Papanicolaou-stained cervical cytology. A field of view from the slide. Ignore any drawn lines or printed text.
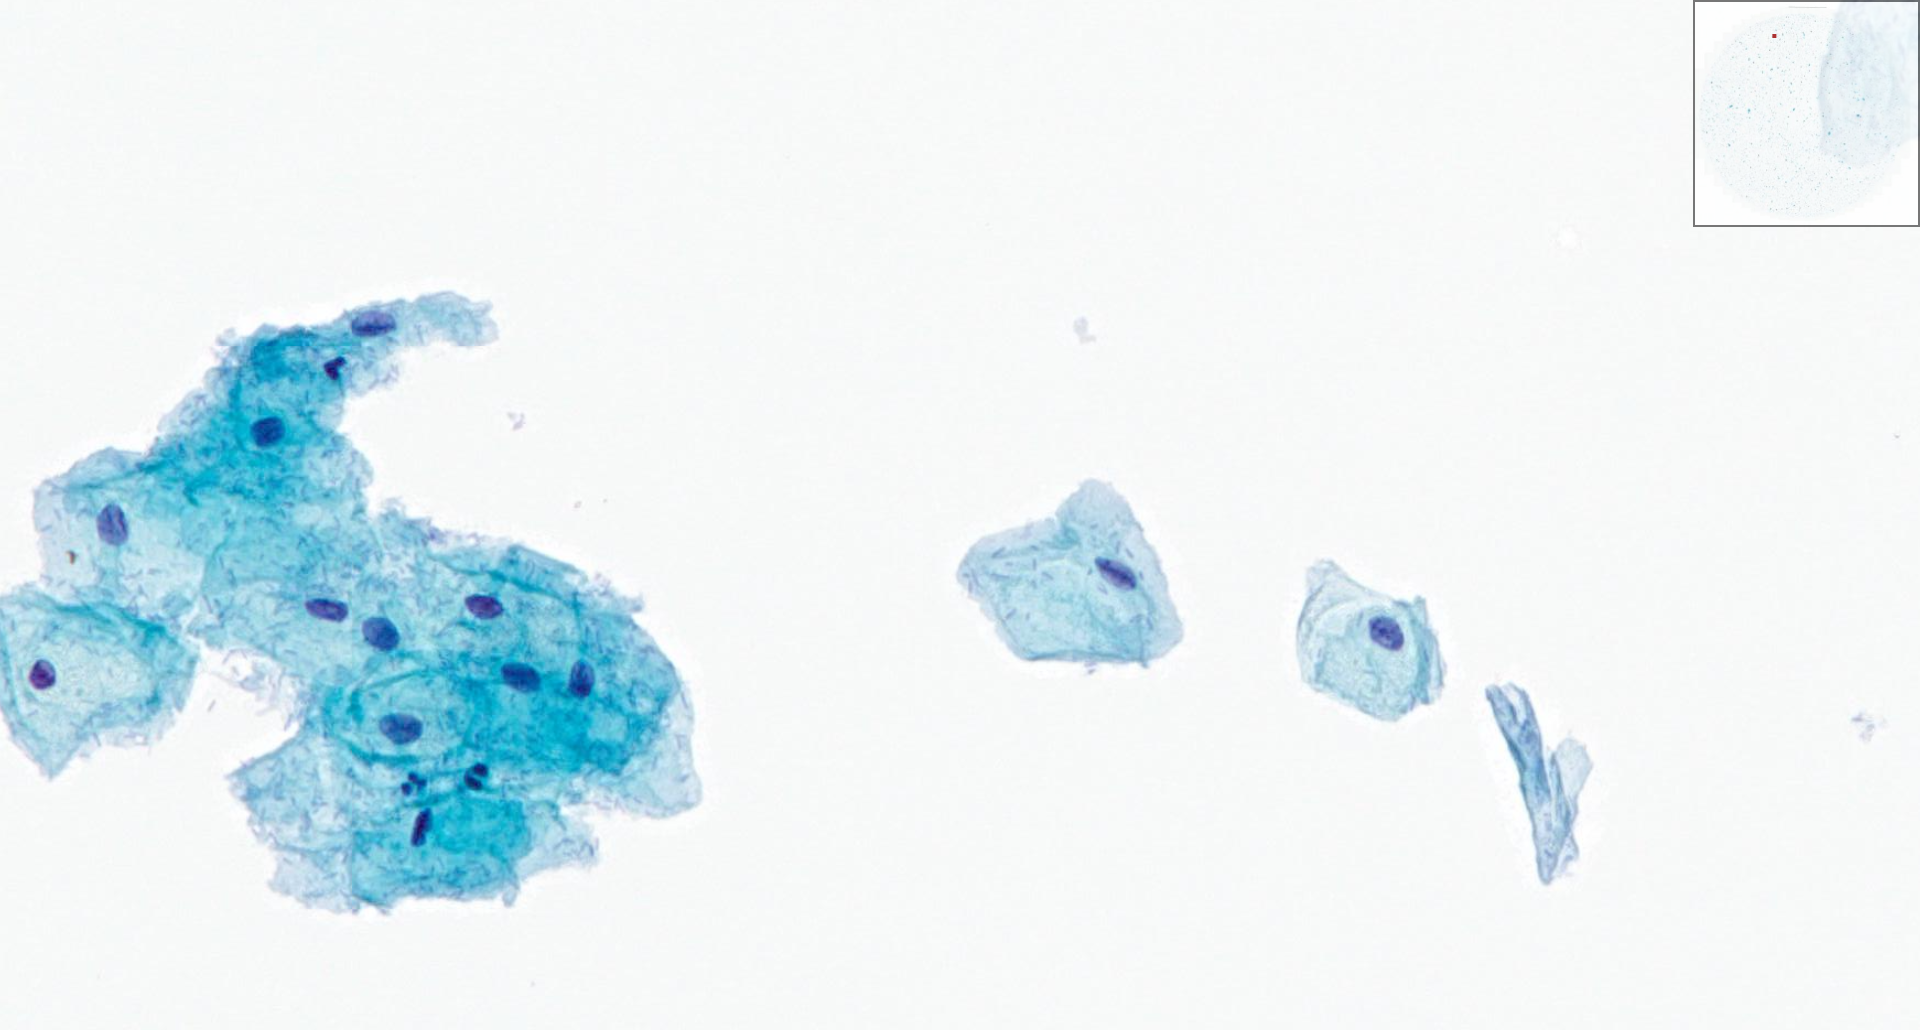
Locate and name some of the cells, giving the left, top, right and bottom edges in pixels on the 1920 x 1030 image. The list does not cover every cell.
Intermediate squamous cell(s) at left=943, top=470, right=1214, bottom=699
Intermediate squamous cell(s) at left=1279, top=540, right=1464, bottom=754